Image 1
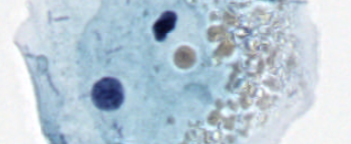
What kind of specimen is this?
Cervical cytology, Papanicolaou stain.
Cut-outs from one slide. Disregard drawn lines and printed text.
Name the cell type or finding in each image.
Seen here: intermediate squamous cell(s) (category: normal cellular component).
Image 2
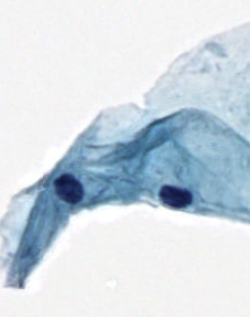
Interpretation: intermediate squamous cell(s).
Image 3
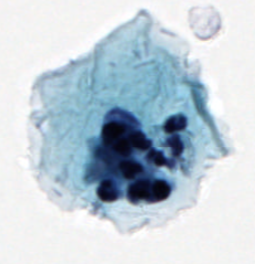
Read as intermediate squamous cell(s).
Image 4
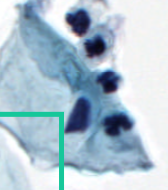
Seen here: intermediate squamous cell(s) (category: normal cellular component).
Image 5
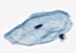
Read as superficial squamous cell(s).